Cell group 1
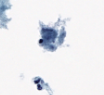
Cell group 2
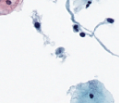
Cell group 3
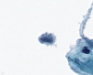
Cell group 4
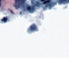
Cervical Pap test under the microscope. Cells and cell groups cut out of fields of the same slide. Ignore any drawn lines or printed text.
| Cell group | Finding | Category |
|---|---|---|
| 1 | Trichomonas vaginalis | organism |
| 2 | Trichomonas vaginalis | organism |
| 3 | Trichomonas vaginalis | organism |
| 4 | Trichomonas vaginalis | organism |